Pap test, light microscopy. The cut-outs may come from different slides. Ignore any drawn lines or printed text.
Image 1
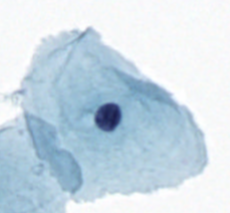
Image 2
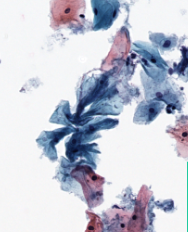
Image 1: intermediate squamous cell(s)
Image 2: Candida spp.